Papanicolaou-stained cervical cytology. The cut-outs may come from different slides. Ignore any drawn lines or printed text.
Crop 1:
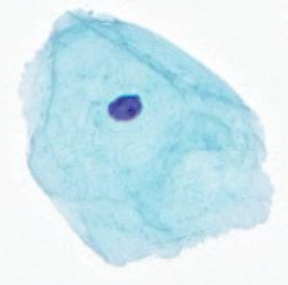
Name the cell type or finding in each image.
Superficial squamous cell(s).
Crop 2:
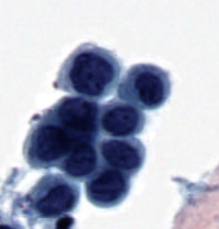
High-grade squamous intraepithelial lesion (HSIL).
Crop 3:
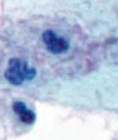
Interpretation: polymorphonuclear neutrophil(s).